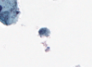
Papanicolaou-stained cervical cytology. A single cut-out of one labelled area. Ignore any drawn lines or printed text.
The finding here is Trichomonas vaginalis.